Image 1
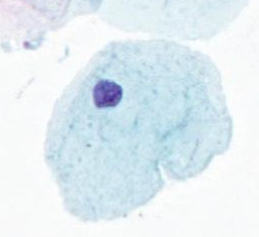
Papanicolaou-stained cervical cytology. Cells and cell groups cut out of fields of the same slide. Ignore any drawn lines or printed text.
{"finding": "intermediate squamous cell(s)", "category": "normal cellular component"}
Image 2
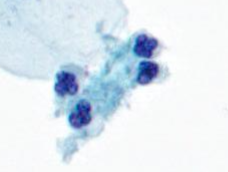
{"finding": "neutrophil(s)"}
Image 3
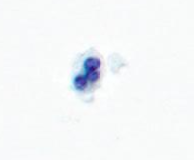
{"finding": "neutrophil(s)"}
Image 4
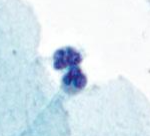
{"finding": "neutrophil(s)"}